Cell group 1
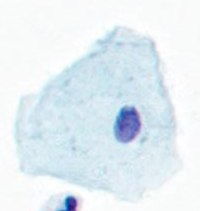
Gynecologic cytology (Pap test).
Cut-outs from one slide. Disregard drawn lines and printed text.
Intermediate squamous cell(s). Category: normal cellular component.
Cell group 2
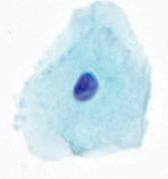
Intermediate squamous cell(s). Category: normal cellular component.
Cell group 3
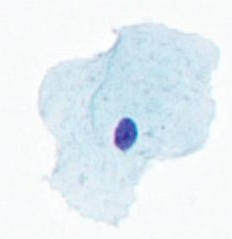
The finding here is intermediate squamous cell(s).
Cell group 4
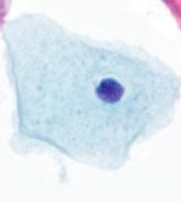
Intermediate squamous cell(s).